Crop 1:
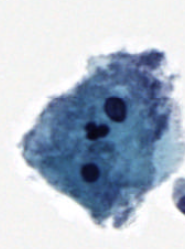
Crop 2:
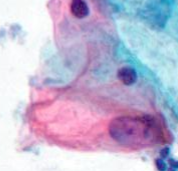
Pap test, light microscopy.
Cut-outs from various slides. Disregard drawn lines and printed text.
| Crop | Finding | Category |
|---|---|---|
| 1 | superficial squamous cell(s) | normal cellular component |
| 2 | ASC-US | epithelial cell abnormality, squamous |